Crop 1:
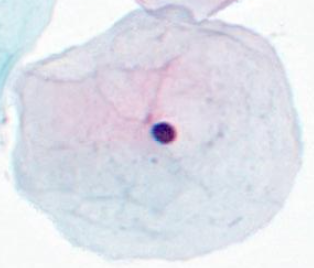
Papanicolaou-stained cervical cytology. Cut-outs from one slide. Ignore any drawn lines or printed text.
Finding: superficial squamous cell(s)
Category: normal cellular component
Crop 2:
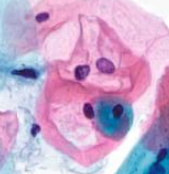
Finding: ASC-US
Category: epithelial cell abnormality, squamous
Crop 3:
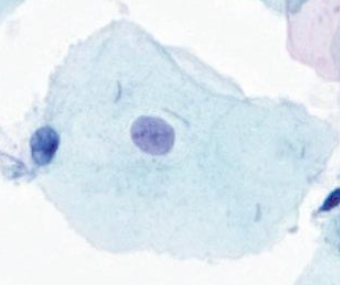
Finding: intermediate squamous cell(s)
Category: normal cellular component
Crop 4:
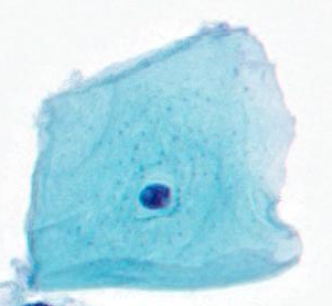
Finding: superficial squamous cell(s)
Category: normal cellular component
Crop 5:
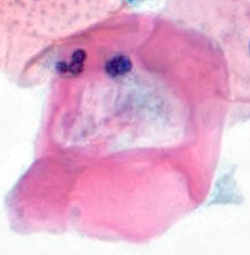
Finding: superficial squamous cell(s)
Category: normal cellular component
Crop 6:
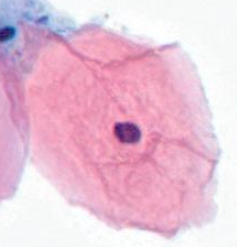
Finding: superficial squamous cell(s)
Category: normal cellular component